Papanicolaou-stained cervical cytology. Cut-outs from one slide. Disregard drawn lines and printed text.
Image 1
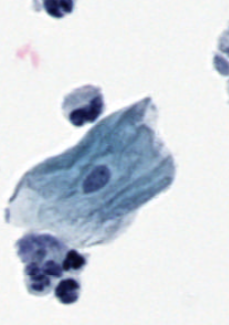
Read as intermediate squamous cell(s).
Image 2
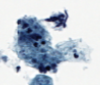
Read as shift in flora suggestive of bacterial vaginosis.
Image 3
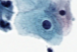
Seen here: intermediate squamous cell(s) (category: normal cellular component).
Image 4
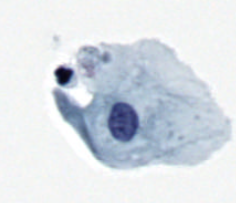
The finding here is intermediate squamous cell(s).
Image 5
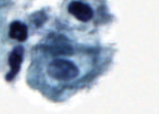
Interpretation: intermediate squamous cell(s).